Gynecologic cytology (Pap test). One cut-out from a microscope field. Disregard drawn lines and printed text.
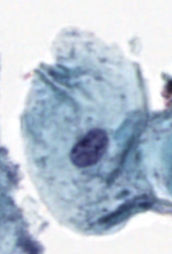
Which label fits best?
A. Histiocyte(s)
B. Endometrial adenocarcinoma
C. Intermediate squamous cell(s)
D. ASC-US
C. Intermediate squamous cell(s)